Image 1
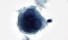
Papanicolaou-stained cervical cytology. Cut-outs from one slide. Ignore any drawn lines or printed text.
{"finding": "HSV-infected cell(s)", "category": "organism"}
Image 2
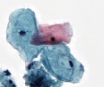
{"finding": "superficial squamous cell(s)", "category": "normal cellular component"}
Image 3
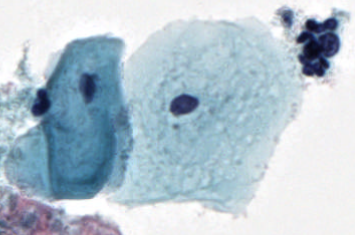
{"finding": "superficial squamous cell(s)", "category": "normal cellular component"}
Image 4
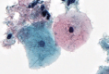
{"finding": "superficial squamous cell(s)", "category": "normal cellular component"}
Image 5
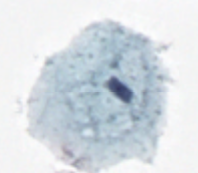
{"finding": "intermediate squamous cell(s)", "category": "normal cellular component"}